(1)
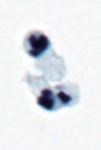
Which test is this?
Gynecologic cytology (Pap test).
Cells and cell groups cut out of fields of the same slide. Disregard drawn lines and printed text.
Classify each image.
The finding here is neutrophil(s).
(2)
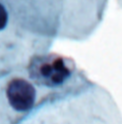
Neutrophil(s).
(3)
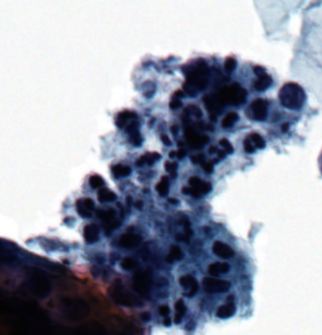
Read as neutrophil(s).
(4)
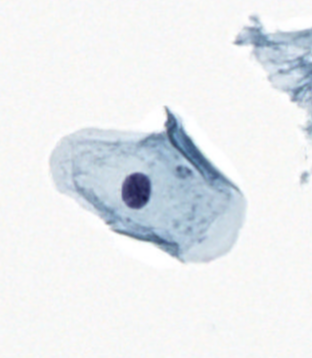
This shows intermediate squamous cell(s).